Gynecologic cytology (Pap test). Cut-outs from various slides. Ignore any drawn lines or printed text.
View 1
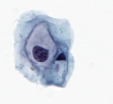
Interpretation: LSIL.
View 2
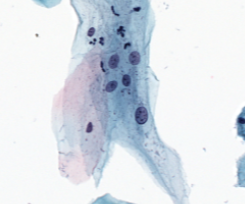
Read as intermediate squamous cell(s).
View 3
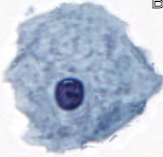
Seen here: intermediate squamous cell(s) (category: normal cellular component).
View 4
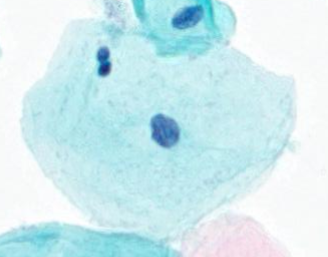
The finding here is intermediate squamous cell(s).
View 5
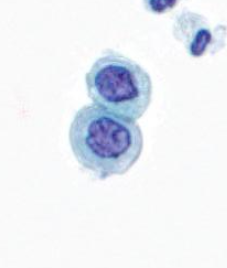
This shows HSIL.
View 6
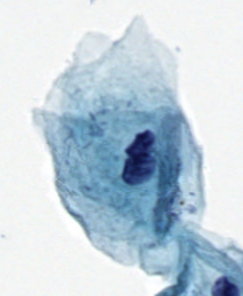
Seen here: intermediate squamous cell(s) (category: normal cellular component).